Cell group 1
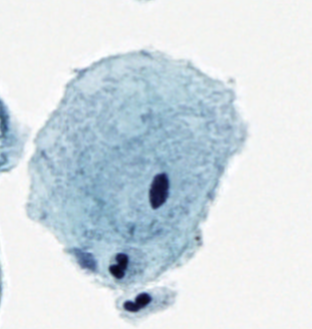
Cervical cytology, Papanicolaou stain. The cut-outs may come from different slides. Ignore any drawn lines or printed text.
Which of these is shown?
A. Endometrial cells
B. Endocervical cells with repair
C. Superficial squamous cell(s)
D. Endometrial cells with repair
C. Superficial squamous cell(s)
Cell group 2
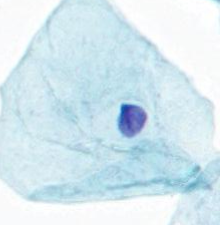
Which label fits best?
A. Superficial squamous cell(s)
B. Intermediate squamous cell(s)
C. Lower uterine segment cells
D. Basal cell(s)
B. Intermediate squamous cell(s)